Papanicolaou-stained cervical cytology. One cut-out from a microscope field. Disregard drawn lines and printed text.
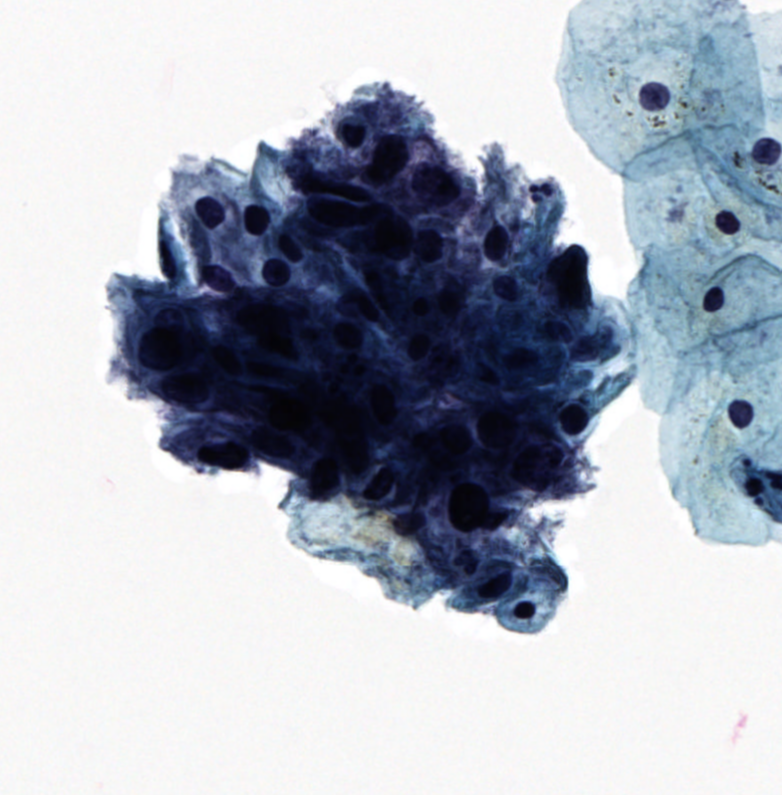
Finding: low-grade squamous intraepithelial lesion (LSIL)
Category: epithelial cell abnormality, squamous